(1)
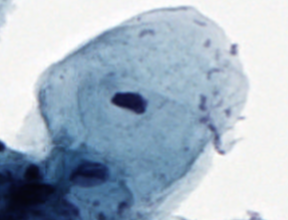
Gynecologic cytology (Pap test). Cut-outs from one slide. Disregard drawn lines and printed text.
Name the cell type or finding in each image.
Interpretation: intermediate squamous cell(s).
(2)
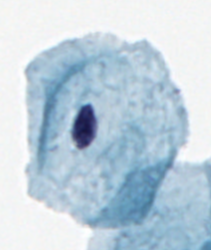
Intermediate squamous cell(s).
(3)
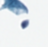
Seen here: Trichomonas vaginalis (category: organism).